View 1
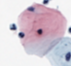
Cervical Pap test under the microscope.
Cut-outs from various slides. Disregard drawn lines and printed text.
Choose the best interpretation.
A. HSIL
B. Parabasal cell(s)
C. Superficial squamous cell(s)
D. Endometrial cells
C. Superficial squamous cell(s)
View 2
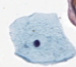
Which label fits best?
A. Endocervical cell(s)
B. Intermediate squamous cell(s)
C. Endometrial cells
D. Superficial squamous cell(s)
D. Superficial squamous cell(s)
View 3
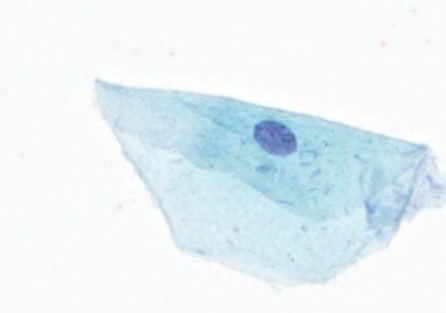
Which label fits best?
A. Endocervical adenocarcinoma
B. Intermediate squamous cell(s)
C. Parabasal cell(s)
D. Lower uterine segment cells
B. Intermediate squamous cell(s)